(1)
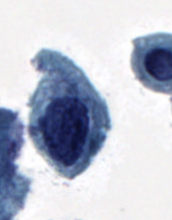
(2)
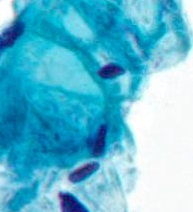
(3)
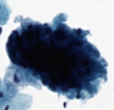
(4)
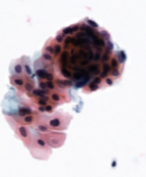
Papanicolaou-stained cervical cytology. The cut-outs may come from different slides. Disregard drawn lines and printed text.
{"image_1": "ASC-H", "image_2": "superficial squamous cell(s)", "image_3": "endocervical cell(s)", "image_4": "LSIL"}